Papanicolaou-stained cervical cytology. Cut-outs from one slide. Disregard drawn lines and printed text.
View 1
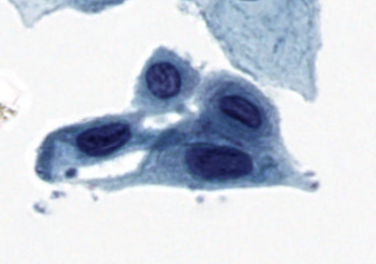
Squamous metaplasia. Category: non-neoplastic finding.
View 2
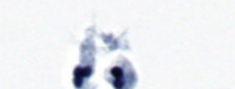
The finding here is polymorphonuclear neutrophil(s).
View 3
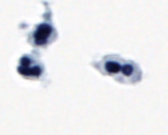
Interpretation: polymorphonuclear neutrophil(s).
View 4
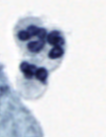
This shows polymorphonuclear neutrophil(s).
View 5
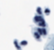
Polymorphonuclear neutrophil(s).